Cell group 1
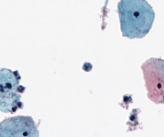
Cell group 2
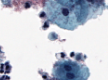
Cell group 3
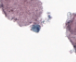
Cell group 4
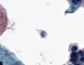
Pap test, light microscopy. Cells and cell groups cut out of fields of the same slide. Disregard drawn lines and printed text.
Cell group 1: Trichomonas vaginalis
Cell group 2: Trichomonas vaginalis
Cell group 3: Trichomonas vaginalis
Cell group 4: Trichomonas vaginalis